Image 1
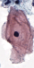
Gynecologic cytology (Pap test).
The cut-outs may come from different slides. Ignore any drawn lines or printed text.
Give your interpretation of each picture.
Seen here: superficial squamous cell(s) (category: normal cellular component).
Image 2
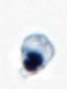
Neutrophil(s).
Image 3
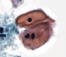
Read as superficial squamous cell(s).
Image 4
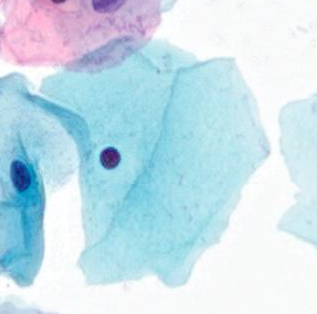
The finding here is superficial squamous cell(s).
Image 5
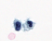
This shows neutrophil(s).